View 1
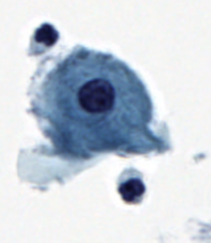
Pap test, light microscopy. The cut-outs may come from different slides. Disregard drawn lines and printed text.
Interpretation: ASC-US.
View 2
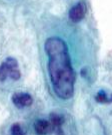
Interpretation: squamous cell carcinoma (SCC).
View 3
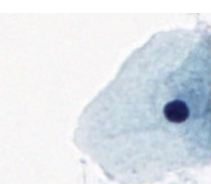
The finding here is intermediate squamous cell(s).
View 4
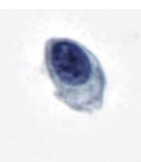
This shows ASC-H.
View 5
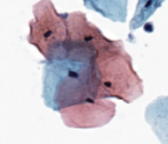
Read as superficial squamous cell(s).
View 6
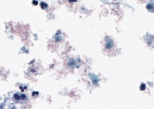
This shows Trichomonas vaginalis.